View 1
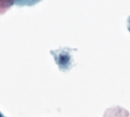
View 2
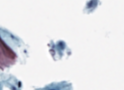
Pap test, light microscopy.
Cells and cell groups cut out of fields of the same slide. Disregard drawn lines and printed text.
View 1: Trichomonas vaginalis
View 2: Trichomonas vaginalis